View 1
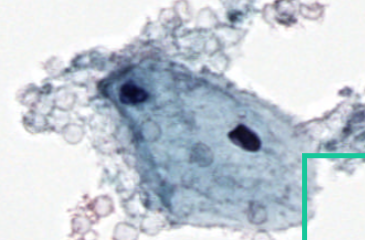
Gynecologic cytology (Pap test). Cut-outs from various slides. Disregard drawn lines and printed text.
Intermediate squamous cell(s). Category: normal cellular component.
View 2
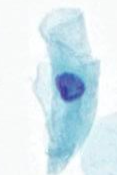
This shows intermediate squamous cell(s).
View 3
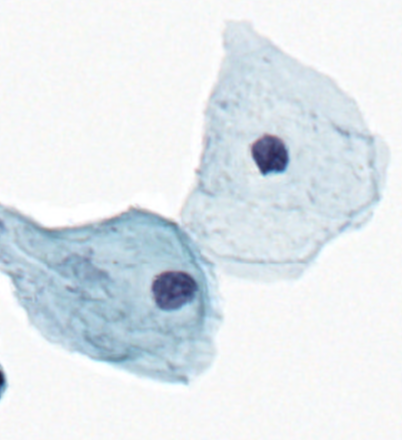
Seen here: intermediate squamous cell(s) (category: normal cellular component).
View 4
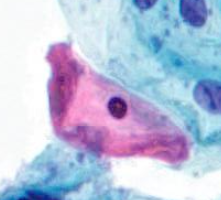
Read as superficial squamous cell(s).
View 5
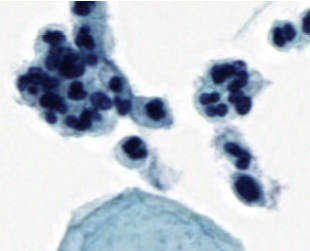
This shows neutrophil(s).